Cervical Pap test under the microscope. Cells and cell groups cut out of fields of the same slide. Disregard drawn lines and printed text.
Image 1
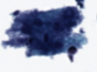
Gardnerella vaginalis.
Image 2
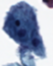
Read as Gardnerella vaginalis.
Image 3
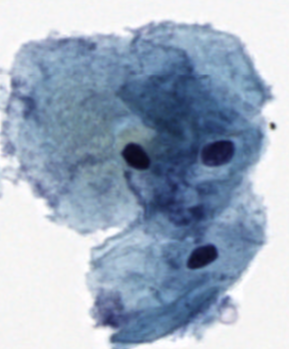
Interpretation: Gardnerella vaginalis.